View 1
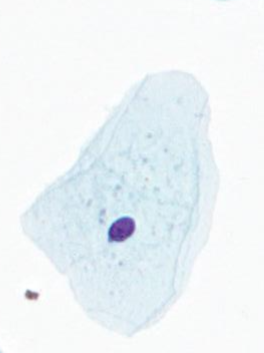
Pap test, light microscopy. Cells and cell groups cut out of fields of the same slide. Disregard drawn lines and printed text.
{"finding": "superficial squamous cell(s)", "category": "normal cellular component"}
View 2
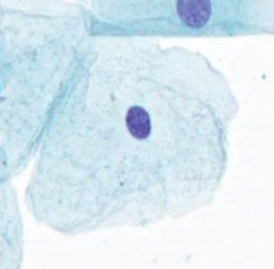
{"finding": "intermediate squamous cell(s)", "category": "normal cellular component"}
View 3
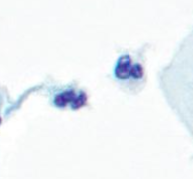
{"finding": "neutrophil(s)"}